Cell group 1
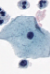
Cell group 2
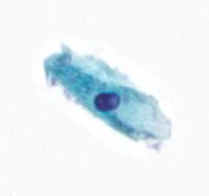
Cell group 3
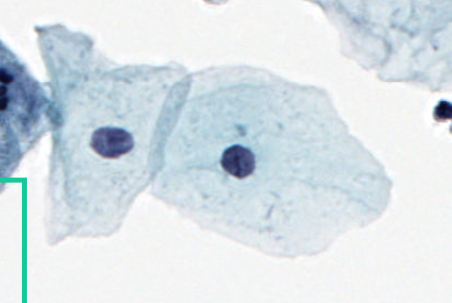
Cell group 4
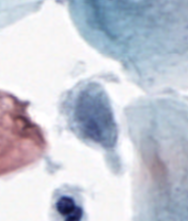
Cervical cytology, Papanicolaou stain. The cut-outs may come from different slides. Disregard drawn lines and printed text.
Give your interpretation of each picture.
Cell group 1: intermediate squamous cell(s)
Cell group 2: intermediate squamous cell(s)
Cell group 3: intermediate squamous cell(s)
Cell group 4: Trichomonas vaginalis